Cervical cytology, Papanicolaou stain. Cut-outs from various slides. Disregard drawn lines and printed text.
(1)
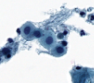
Finding: parabasal cell(s)
Category: normal cellular component
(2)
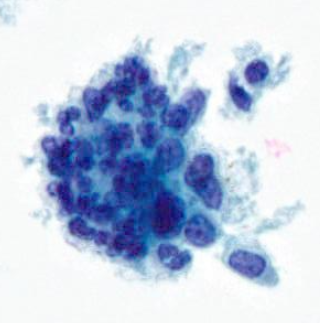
Finding: squamous cell(s) with repair
Category: non-neoplastic finding
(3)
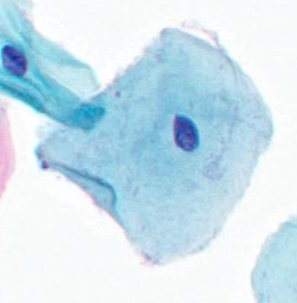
Finding: intermediate squamous cell(s)
Category: normal cellular component
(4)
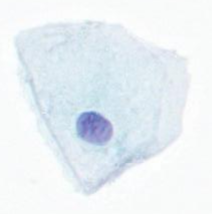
Finding: intermediate squamous cell(s)
Category: normal cellular component
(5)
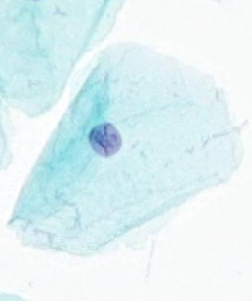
Finding: intermediate squamous cell(s)
Category: normal cellular component
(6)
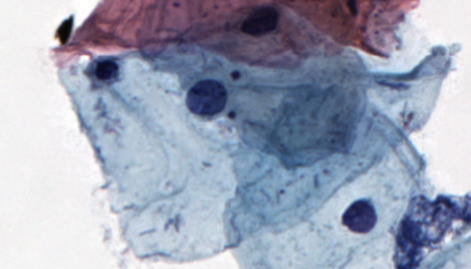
Finding: intermediate squamous cell(s)
Category: normal cellular component
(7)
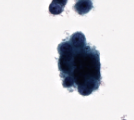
Finding: atypical glandular cells, NOS
Category: epithelial cell abnormality, glandular
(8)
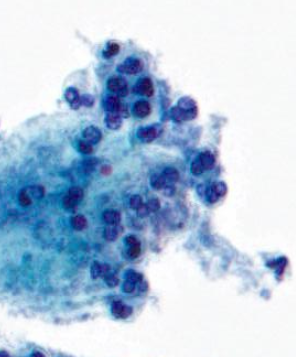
Finding: neutrophil(s)